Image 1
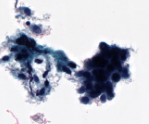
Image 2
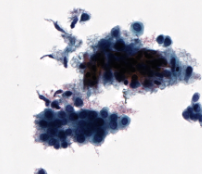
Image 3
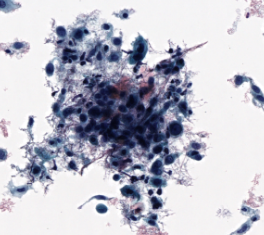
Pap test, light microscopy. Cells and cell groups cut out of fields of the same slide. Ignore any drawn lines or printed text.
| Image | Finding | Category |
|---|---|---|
| 1 | squamous cell carcinoma | epithelial cell abnormality, squamous |
| 2 | squamous cell carcinoma | epithelial cell abnormality, squamous |
| 3 | squamous cell carcinoma | epithelial cell abnormality, squamous |